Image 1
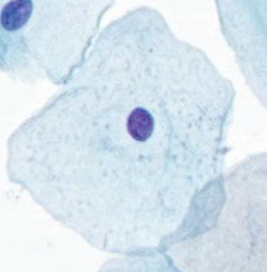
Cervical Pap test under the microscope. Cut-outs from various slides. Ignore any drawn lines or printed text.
Finding: intermediate squamous cell(s)
Category: normal cellular component
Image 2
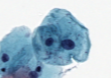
Finding: intermediate squamous cell(s)
Category: normal cellular component
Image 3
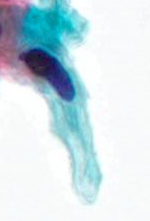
Finding: high-grade squamous intraepithelial lesion (HSIL)
Category: epithelial cell abnormality, squamous
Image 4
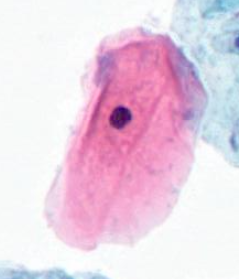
Finding: superficial squamous cell(s)
Category: normal cellular component